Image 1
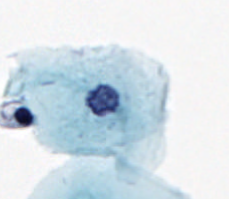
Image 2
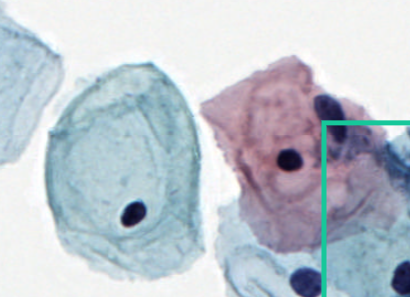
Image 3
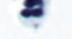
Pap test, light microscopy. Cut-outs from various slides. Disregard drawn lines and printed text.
{"image_1": "intermediate squamous cell(s)", "image_2": "superficial squamous cell(s)", "image_3": "neutrophil(s)"}